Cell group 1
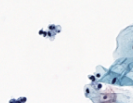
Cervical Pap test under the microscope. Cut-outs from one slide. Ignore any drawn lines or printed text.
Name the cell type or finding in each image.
Interpretation: neutrophil(s).
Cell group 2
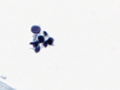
Read as neutrophil(s).
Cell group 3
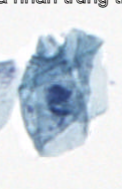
Interpretation: intermediate squamous cell(s).
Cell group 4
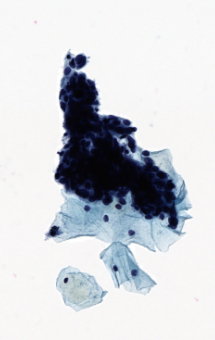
Seen here: atypical squamous cells, cannot exclude HSIL (ASC-H) (category: epithelial cell abnormality, squamous).
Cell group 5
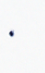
Neutrophil(s).
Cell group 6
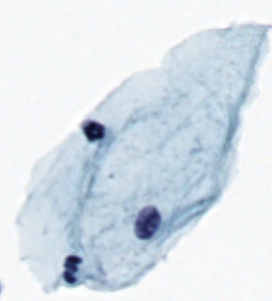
Intermediate squamous cell(s).
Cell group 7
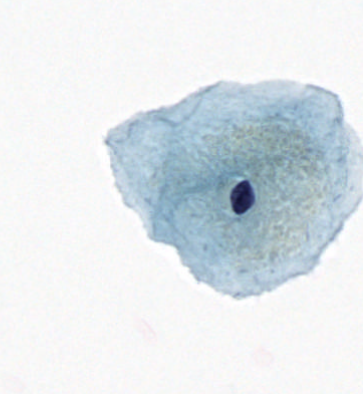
Interpretation: intermediate squamous cell(s).
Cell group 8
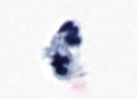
This shows neutrophil(s).